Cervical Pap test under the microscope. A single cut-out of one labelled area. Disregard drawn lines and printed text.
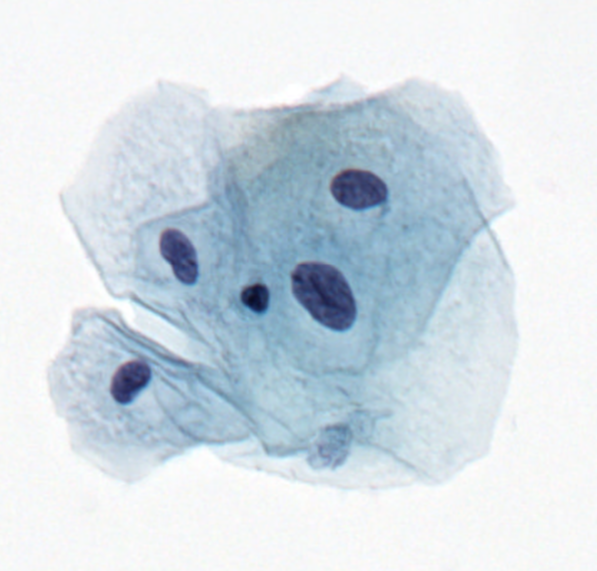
Finding: intermediate squamous cell(s)
Category: normal cellular component